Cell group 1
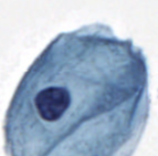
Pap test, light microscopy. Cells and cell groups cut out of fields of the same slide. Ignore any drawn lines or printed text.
{"finding": "intermediate squamous cell(s)", "category": "normal cellular component"}
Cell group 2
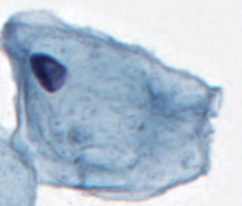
{"finding": "intermediate squamous cell(s)", "category": "normal cellular component"}
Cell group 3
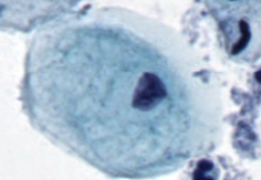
{"finding": "intermediate squamous cell(s)", "category": "normal cellular component"}
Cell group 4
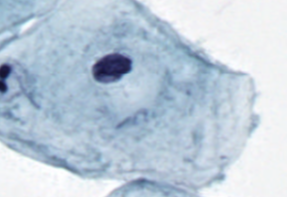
{"finding": "superficial squamous cell(s)", "category": "normal cellular component"}
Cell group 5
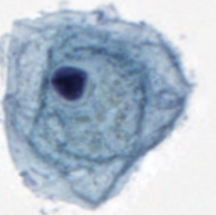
{"finding": "superficial squamous cell(s)", "category": "normal cellular component"}
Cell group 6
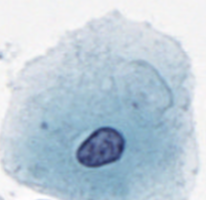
{"finding": "intermediate squamous cell(s)", "category": "normal cellular component"}
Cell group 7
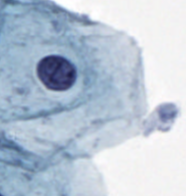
{"finding": "intermediate squamous cell(s)", "category": "normal cellular component"}
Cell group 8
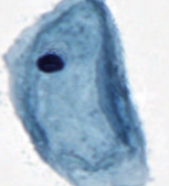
{"finding": "superficial squamous cell(s)", "category": "normal cellular component"}